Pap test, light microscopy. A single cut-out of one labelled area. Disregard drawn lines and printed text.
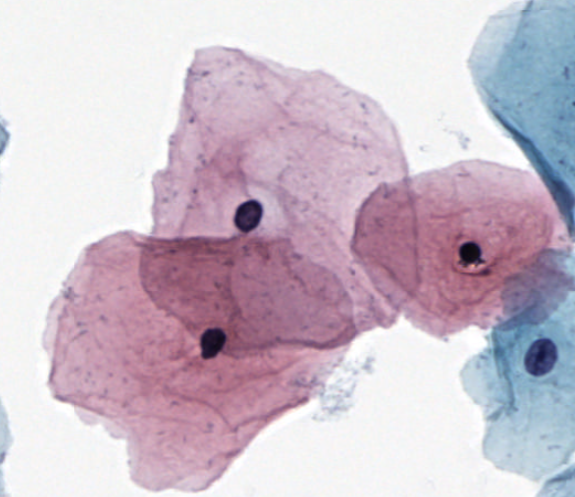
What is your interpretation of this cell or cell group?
Seen here: superficial squamous cell(s) (category: normal cellular component).